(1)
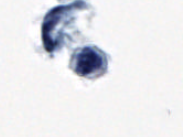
Gynecologic cytology (Pap test).
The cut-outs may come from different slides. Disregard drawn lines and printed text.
The finding here is histiocyte(s).
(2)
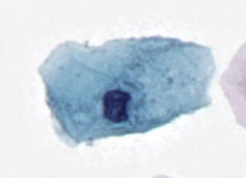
This shows intermediate squamous cell(s).
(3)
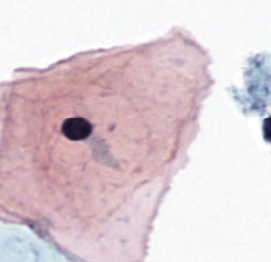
Seen here: superficial squamous cell(s) (category: normal cellular component).
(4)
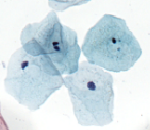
Intermediate squamous cell(s). Category: normal cellular component.
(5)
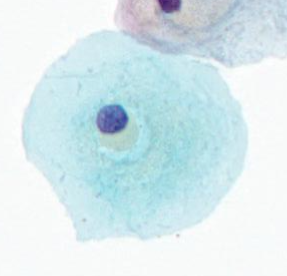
Interpretation: intermediate squamous cell(s).